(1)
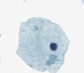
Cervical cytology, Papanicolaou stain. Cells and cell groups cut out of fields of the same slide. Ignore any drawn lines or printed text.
Finding: intermediate squamous cell(s)
Category: normal cellular component
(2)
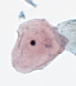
Finding: superficial squamous cell(s)
Category: normal cellular component
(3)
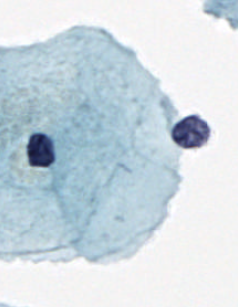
Finding: intermediate squamous cell(s)
Category: normal cellular component
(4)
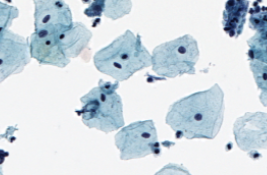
Finding: intermediate squamous cell(s)
Category: normal cellular component